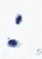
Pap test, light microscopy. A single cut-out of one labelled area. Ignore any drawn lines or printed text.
Finding: polymorphonuclear neutrophil(s)